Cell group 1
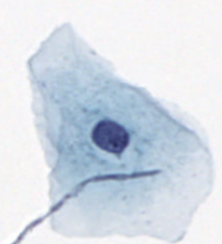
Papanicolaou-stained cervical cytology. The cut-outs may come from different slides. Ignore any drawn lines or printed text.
{"finding": "intermediate squamous cell(s)", "category": "normal cellular component"}
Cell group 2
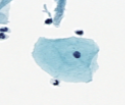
{"finding": "intermediate squamous cell(s)", "category": "normal cellular component"}
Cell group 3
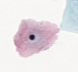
{"finding": "superficial squamous cell(s)", "category": "normal cellular component"}
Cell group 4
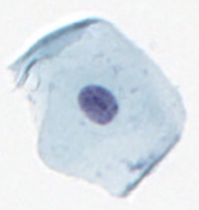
{"finding": "intermediate squamous cell(s)", "category": "normal cellular component"}
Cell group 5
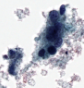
{"finding": "HSIL", "category": "epithelial cell abnormality, squamous"}